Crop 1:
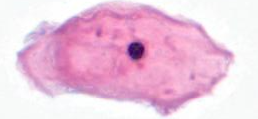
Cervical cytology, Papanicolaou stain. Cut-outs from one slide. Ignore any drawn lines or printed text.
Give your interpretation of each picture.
Superficial squamous cell(s). Category: normal cellular component.
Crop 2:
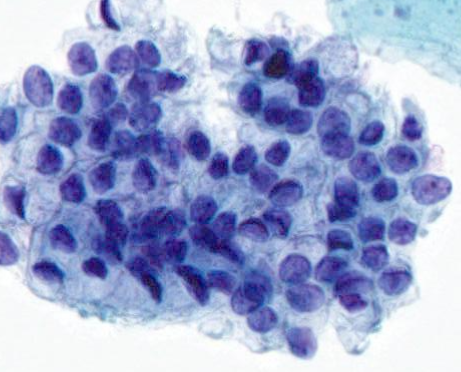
Read as endocervical glandular cell(s).
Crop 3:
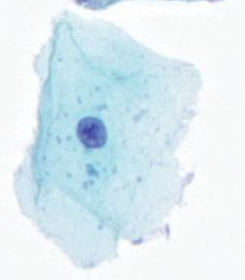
Intermediate squamous cell(s).
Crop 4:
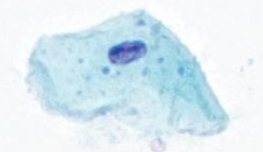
Interpretation: intermediate squamous cell(s).
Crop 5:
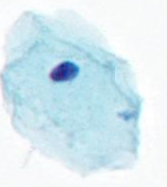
Intermediate squamous cell(s).